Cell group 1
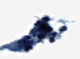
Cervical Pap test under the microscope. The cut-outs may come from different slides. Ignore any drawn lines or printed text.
{"finding": "neutrophil(s)"}
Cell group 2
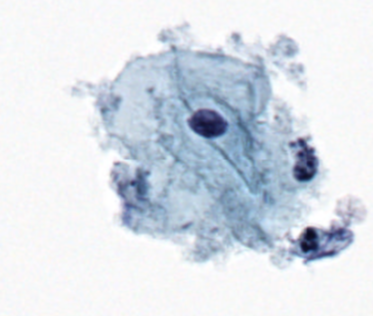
{"finding": "intermediate squamous cell(s)", "category": "normal cellular component"}
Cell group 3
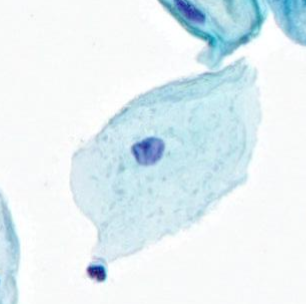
{"finding": "intermediate squamous cell(s)", "category": "normal cellular component"}
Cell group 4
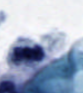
{"finding": "neutrophil(s)"}